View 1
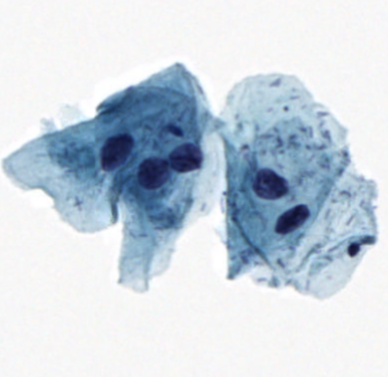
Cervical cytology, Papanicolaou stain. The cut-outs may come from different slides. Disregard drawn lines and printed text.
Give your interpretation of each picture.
Read as intermediate squamous cell(s).
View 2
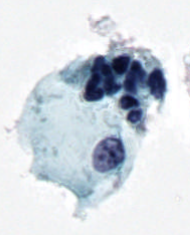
This shows intermediate squamous cell(s).